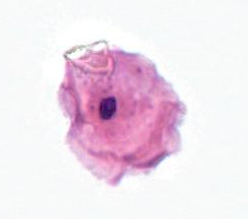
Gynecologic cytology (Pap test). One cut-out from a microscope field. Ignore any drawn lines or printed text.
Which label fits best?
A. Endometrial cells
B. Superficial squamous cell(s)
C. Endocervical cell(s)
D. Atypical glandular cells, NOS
B. Superficial squamous cell(s)